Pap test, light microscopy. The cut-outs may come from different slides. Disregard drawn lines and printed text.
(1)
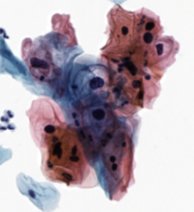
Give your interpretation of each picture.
Interpretation: low-grade squamous intraepithelial lesion (LSIL).
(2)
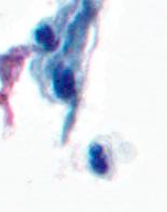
This shows polymorphonuclear neutrophil(s).
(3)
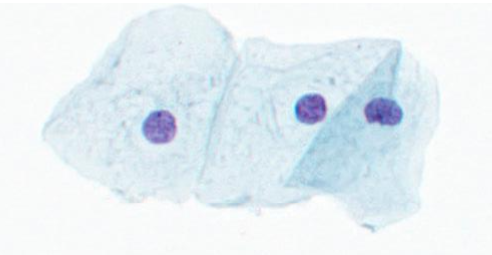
Interpretation: intermediate squamous cell(s).